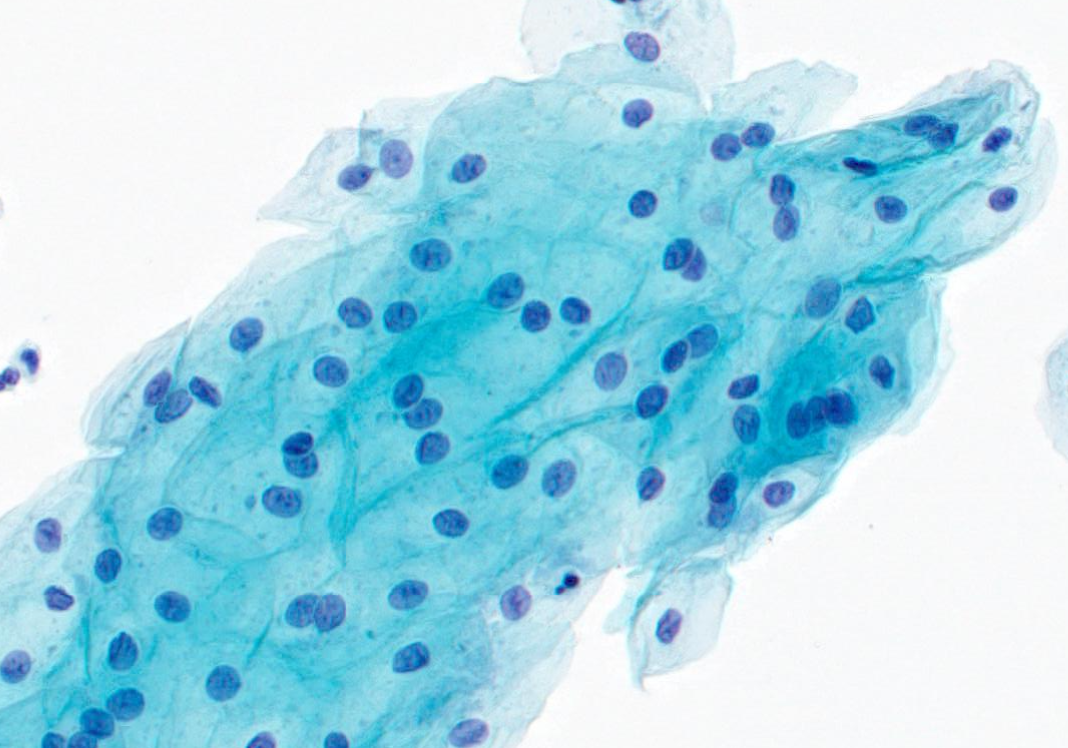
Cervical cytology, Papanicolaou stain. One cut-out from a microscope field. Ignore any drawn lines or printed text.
{"finding": "intermediate squamous cell(s)", "category": "normal cellular component"}